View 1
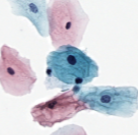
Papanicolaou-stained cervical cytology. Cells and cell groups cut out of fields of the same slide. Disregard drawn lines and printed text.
Finding: intermediate squamous cell(s)
Category: normal cellular component
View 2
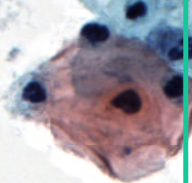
Finding: superficial squamous cell(s)
Category: normal cellular component
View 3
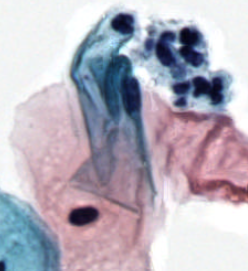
Finding: superficial squamous cell(s)
Category: normal cellular component
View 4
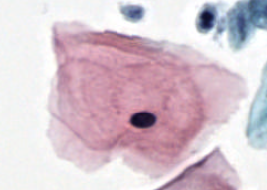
Finding: superficial squamous cell(s)
Category: normal cellular component